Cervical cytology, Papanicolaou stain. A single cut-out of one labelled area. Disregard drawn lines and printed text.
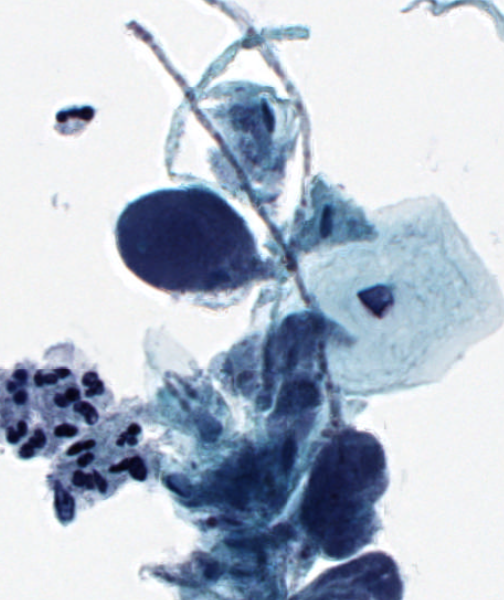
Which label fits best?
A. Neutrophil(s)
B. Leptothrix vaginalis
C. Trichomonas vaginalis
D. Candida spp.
D. Candida spp.